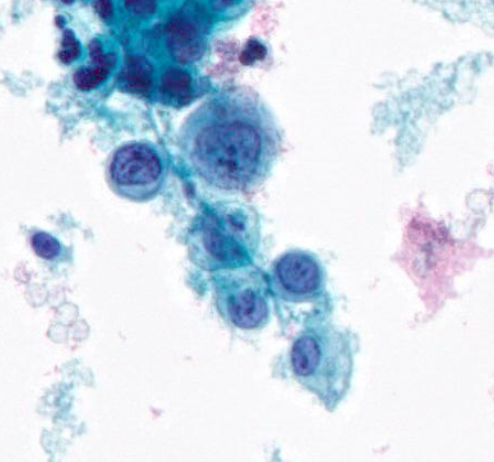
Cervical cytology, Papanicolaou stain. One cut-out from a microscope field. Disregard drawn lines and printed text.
Finding: endocervical adenocarcinoma
Category: epithelial cell abnormality, glandular